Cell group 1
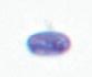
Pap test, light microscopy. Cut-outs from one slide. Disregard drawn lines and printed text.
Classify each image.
The finding here is lymphocyte(s).
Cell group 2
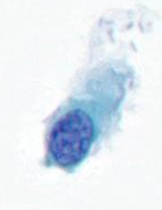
Seen here: squamous metaplasia (category: non-neoplastic finding).
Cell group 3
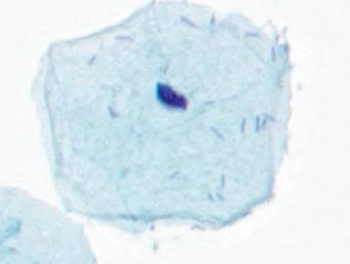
Seen here: superficial squamous cell(s) (category: normal cellular component).
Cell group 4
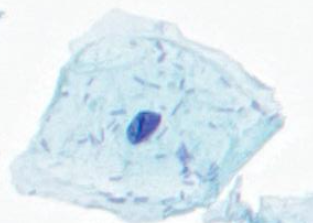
Intermediate squamous cell(s). Category: normal cellular component.
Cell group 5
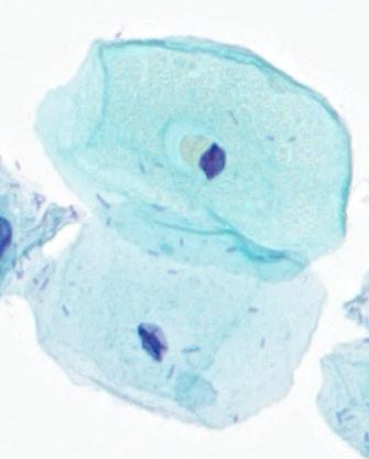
Superficial squamous cell(s). Category: normal cellular component.
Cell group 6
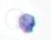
Lymphocyte(s).